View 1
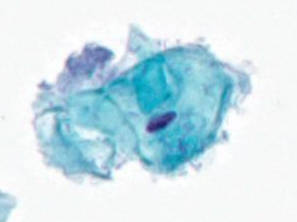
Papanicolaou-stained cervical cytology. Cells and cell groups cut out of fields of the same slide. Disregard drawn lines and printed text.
Finding: intermediate squamous cell(s)
Category: normal cellular component
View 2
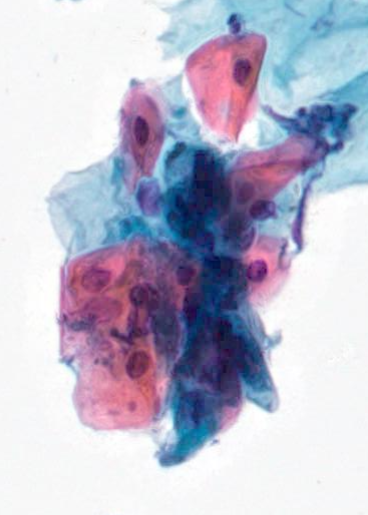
Finding: ASC-US
Category: epithelial cell abnormality, squamous